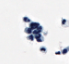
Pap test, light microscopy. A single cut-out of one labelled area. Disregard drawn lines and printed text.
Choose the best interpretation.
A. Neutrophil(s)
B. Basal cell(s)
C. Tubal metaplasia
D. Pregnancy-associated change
A. Neutrophil(s)